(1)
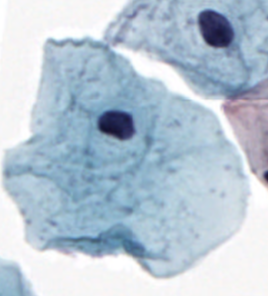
Papanicolaou-stained cervical cytology.
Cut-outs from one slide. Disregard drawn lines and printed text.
{"finding": "superficial squamous cell(s)", "category": "normal cellular component"}
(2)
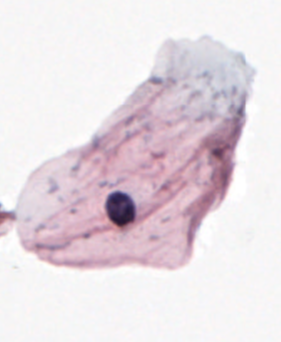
{"finding": "superficial squamous cell(s)", "category": "normal cellular component"}
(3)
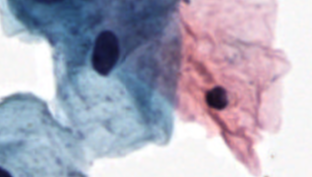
{"finding": "superficial squamous cell(s)", "category": "normal cellular component"}
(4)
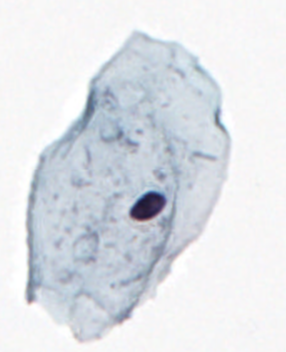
{"finding": "superficial squamous cell(s)", "category": "normal cellular component"}
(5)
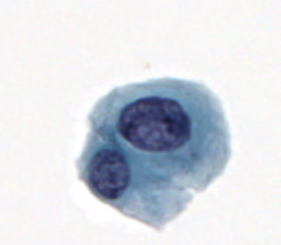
{"finding": "LSIL", "category": "epithelial cell abnormality, squamous"}